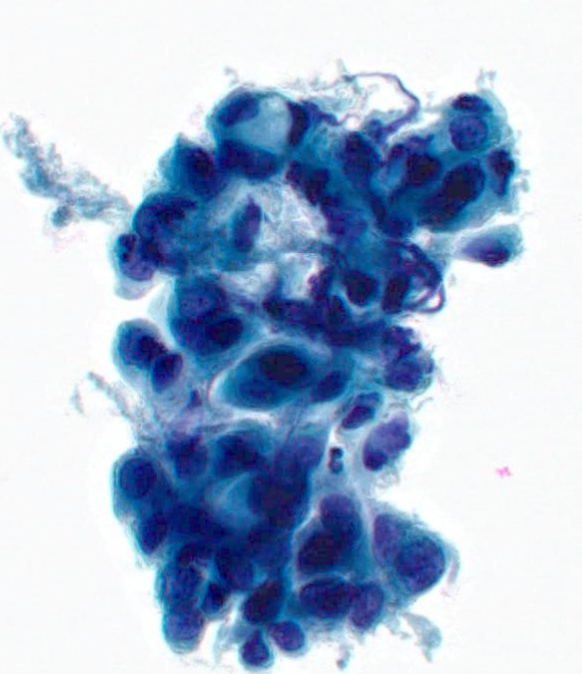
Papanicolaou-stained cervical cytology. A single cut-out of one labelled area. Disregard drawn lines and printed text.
Interpretation: HSIL.